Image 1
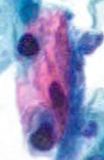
Cervical Pap test under the microscope.
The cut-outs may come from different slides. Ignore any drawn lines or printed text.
Finding: ASC-US
Category: epithelial cell abnormality, squamous
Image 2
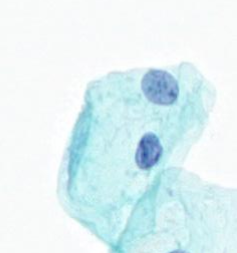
Finding: intermediate squamous cell(s)
Category: normal cellular component
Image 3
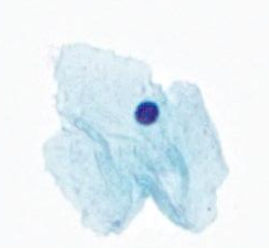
Finding: superficial squamous cell(s)
Category: normal cellular component